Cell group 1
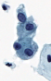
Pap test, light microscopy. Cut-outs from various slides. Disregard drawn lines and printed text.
The finding here is squamous metaplasia.
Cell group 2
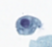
Squamous metaplasia.
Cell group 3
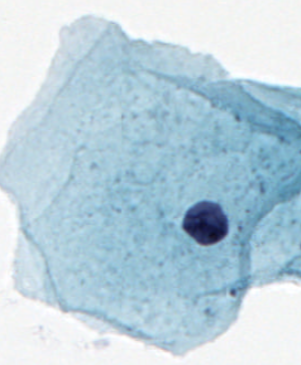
This shows intermediate squamous cell(s).
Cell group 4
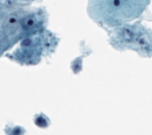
This shows Trichomonas vaginalis.
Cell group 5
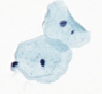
Read as superficial squamous cell(s).